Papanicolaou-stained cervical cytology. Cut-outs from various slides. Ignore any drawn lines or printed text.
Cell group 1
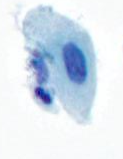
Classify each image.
Read as intermediate squamous cell(s).
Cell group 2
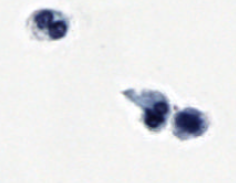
This shows polymorphonuclear neutrophil(s).
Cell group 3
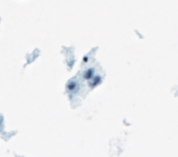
The finding here is Trichomonas vaginalis.
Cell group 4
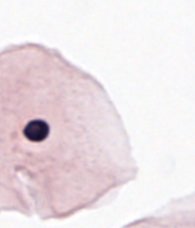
Superficial squamous cell(s). Category: normal cellular component.
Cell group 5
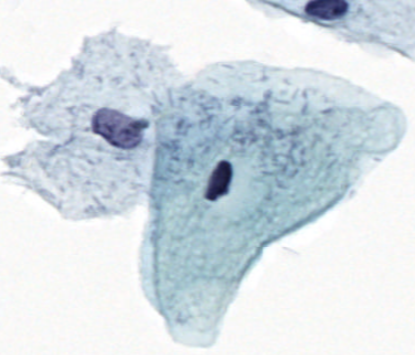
This shows superficial squamous cell(s).